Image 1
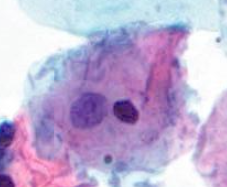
Papanicolaou-stained cervical cytology.
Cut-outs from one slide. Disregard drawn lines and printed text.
Finding: superficial squamous cell(s)
Category: normal cellular component
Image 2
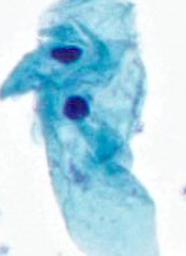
Finding: superficial squamous cell(s)
Category: normal cellular component
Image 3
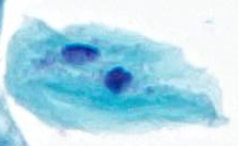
Finding: superficial squamous cell(s)
Category: normal cellular component
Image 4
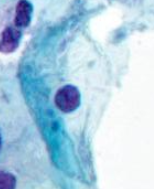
Finding: superficial squamous cell(s)
Category: normal cellular component
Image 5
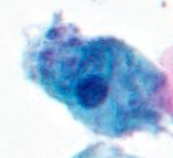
Finding: Gardnerella vaginalis (shift in flora suggestive of bacterial vaginosis)
Category: organism
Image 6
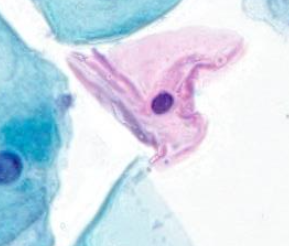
Finding: superficial squamous cell(s)
Category: normal cellular component